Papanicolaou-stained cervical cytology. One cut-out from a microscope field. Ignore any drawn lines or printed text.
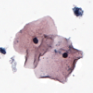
Superficial squamous cell(s).